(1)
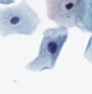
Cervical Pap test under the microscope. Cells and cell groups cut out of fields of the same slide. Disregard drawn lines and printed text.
Read as intermediate squamous cell(s).
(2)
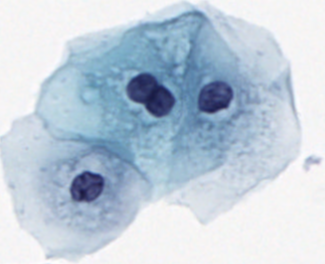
Read as intermediate squamous cell(s).
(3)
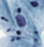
Seen here: intermediate squamous cell(s) (category: normal cellular component).
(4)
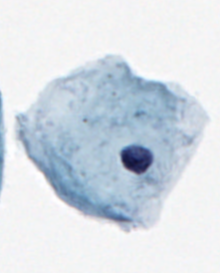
Intermediate squamous cell(s). Category: normal cellular component.